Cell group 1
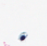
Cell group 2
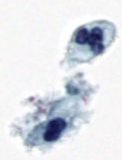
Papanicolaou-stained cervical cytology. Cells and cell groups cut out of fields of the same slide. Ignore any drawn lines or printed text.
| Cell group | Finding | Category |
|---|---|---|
| 1 | polymorphonuclear neutrophil(s) | - |
| 2 | polymorphonuclear neutrophil(s) | - |